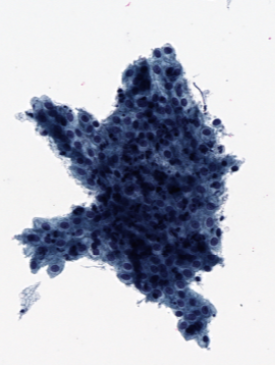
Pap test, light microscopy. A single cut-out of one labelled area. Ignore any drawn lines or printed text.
Interpretation: parabasal cell(s).